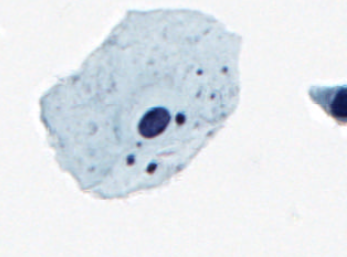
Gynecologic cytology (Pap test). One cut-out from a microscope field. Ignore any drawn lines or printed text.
Read as intermediate squamous cell(s).